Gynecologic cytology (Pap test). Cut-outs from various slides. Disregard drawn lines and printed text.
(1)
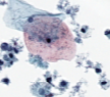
This shows superficial squamous cell(s).
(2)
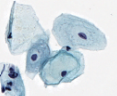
Seen here: superficial squamous cell(s) (category: normal cellular component).